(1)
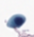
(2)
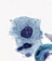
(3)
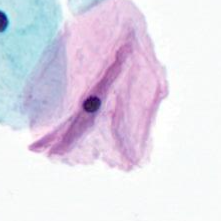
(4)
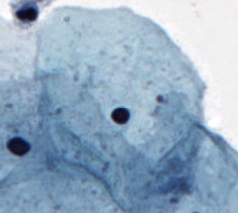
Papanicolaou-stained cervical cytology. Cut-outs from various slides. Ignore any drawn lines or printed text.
{"image_1": "squamous metaplasia", "image_2": "LSIL", "image_3": "superficial squamous cell(s)", "image_4": "superficial squamous cell(s)"}